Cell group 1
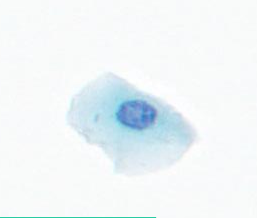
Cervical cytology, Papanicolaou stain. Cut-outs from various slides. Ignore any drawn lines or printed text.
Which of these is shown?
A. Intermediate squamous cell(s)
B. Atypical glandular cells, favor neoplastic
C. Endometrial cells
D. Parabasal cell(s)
D. Parabasal cell(s)
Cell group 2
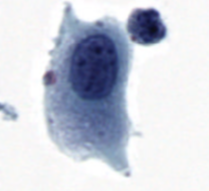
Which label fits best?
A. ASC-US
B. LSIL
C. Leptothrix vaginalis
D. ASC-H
D. ASC-H
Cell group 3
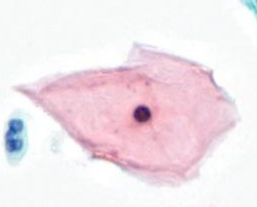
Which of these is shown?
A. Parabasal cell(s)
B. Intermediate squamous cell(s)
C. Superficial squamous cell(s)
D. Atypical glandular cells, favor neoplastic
C. Superficial squamous cell(s)